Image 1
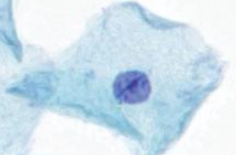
Cervical Pap test under the microscope.
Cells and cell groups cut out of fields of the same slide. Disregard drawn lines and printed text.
Finding: intermediate squamous cell(s)
Category: normal cellular component
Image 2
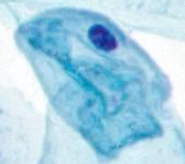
Finding: intermediate squamous cell(s)
Category: normal cellular component
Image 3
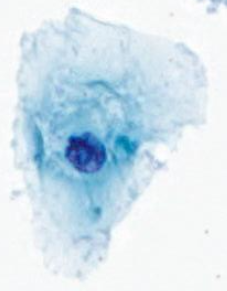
Finding: intermediate squamous cell(s)
Category: normal cellular component
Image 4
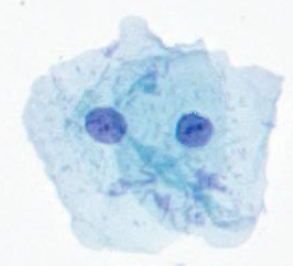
Finding: intermediate squamous cell(s)
Category: normal cellular component
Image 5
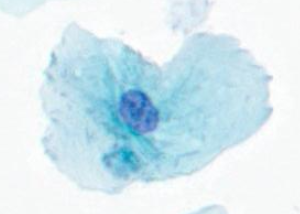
Finding: intermediate squamous cell(s)
Category: normal cellular component
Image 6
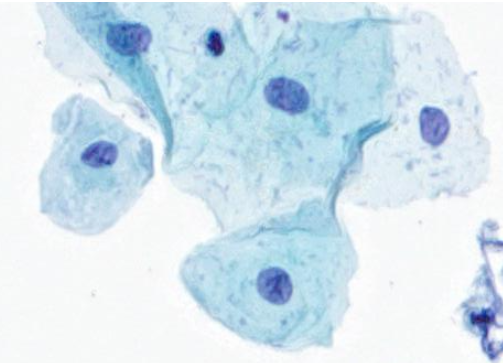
Finding: intermediate squamous cell(s)
Category: normal cellular component